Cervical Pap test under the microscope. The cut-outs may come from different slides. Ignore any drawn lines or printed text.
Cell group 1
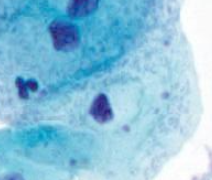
Finding: superficial squamous cell(s)
Category: normal cellular component
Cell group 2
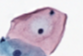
Finding: superficial squamous cell(s)
Category: normal cellular component